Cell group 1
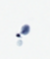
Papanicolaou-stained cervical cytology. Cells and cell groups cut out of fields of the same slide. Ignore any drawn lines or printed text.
{"finding": "Trichomonas vaginalis", "category": "organism"}
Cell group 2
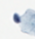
{"finding": "Trichomonas vaginalis", "category": "organism"}
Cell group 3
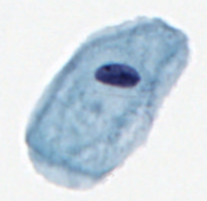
{"finding": "intermediate squamous cell(s)", "category": "normal cellular component"}
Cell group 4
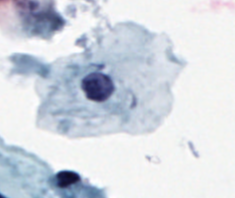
{"finding": "squamous cell(s) with repair", "category": "non-neoplastic finding"}
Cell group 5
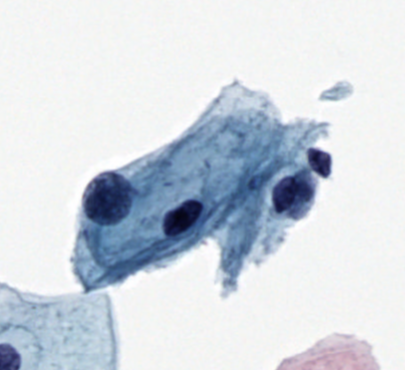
{"finding": "intermediate squamous cell(s)", "category": "normal cellular component"}